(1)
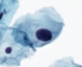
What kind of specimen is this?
Cervical Pap test under the microscope.
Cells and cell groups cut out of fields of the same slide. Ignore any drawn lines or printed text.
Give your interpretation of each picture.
Interpretation: LSIL.
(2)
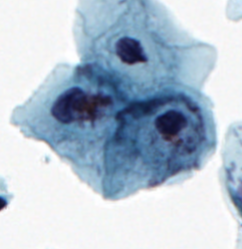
Seen here: ASC-US (category: epithelial cell abnormality, squamous).
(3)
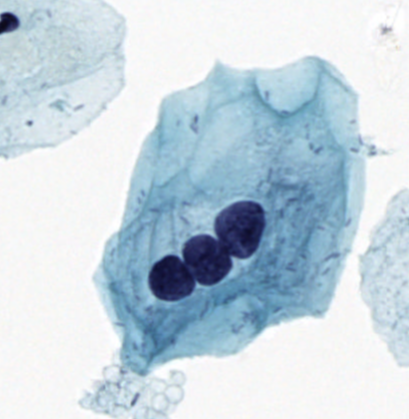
LSIL.
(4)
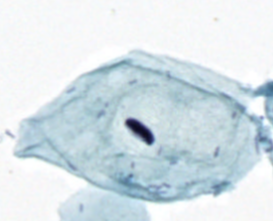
Seen here: superficial squamous cell(s) (category: normal cellular component).
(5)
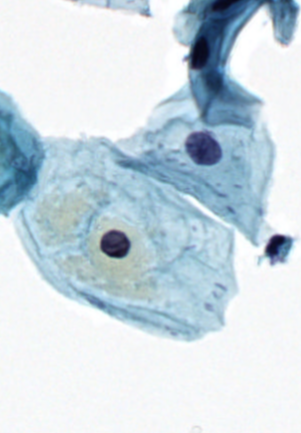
Intermediate squamous cell(s). Category: normal cellular component.
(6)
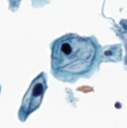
The finding here is ASC-US.
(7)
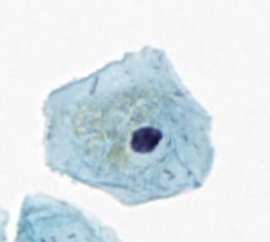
Intermediate squamous cell(s). Category: normal cellular component.
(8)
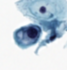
Read as LSIL.